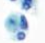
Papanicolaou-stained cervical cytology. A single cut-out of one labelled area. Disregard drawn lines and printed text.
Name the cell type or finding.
Seen here: Trichomonas vaginalis (category: organism).